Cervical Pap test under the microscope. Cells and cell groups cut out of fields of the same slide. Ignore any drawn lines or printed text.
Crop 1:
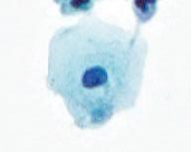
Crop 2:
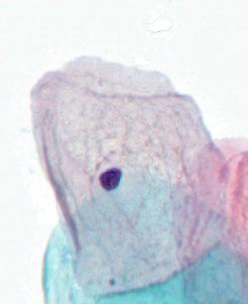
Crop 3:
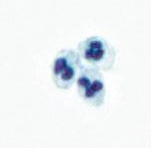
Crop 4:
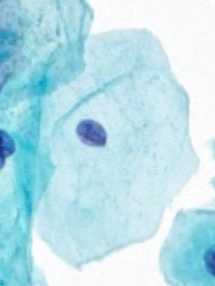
Crop 1: intermediate squamous cell(s)
Crop 2: superficial squamous cell(s)
Crop 3: neutrophil(s)
Crop 4: intermediate squamous cell(s)